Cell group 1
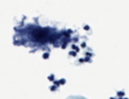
Gynecologic cytology (Pap test).
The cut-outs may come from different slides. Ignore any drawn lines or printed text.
The finding here is bacteria morphologically consistent with Actinomyces spp.
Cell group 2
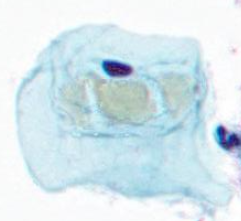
Superficial squamous cell(s). Category: normal cellular component.
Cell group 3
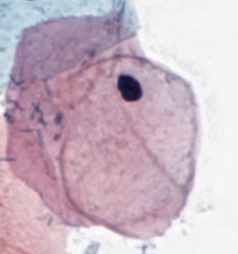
Interpretation: superficial squamous cell(s).
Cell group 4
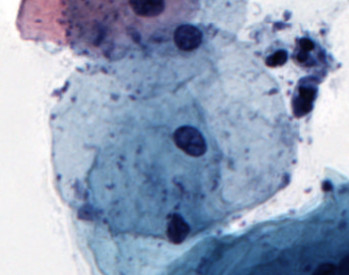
Intermediate squamous cell(s).
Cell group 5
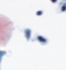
This shows Trichomonas vaginalis.